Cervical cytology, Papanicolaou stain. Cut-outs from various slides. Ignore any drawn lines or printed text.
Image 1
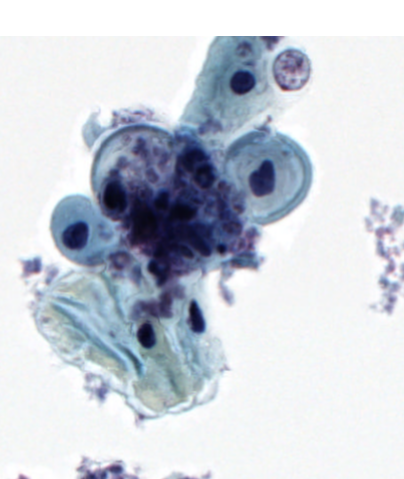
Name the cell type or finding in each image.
Parabasal cell(s).
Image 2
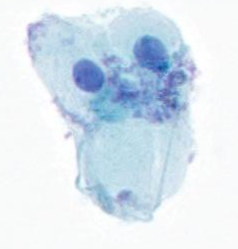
Read as intermediate squamous cell(s).
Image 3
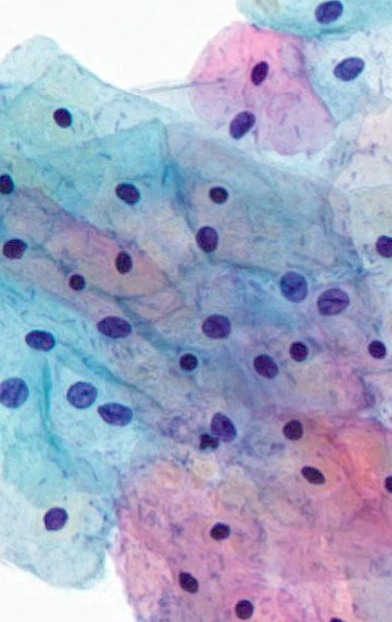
Interpretation: intermediate squamous cell(s).
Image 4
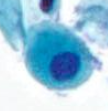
The finding here is squamous metaplasia.